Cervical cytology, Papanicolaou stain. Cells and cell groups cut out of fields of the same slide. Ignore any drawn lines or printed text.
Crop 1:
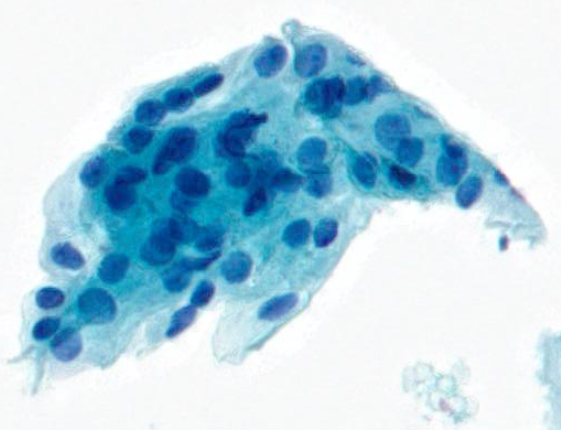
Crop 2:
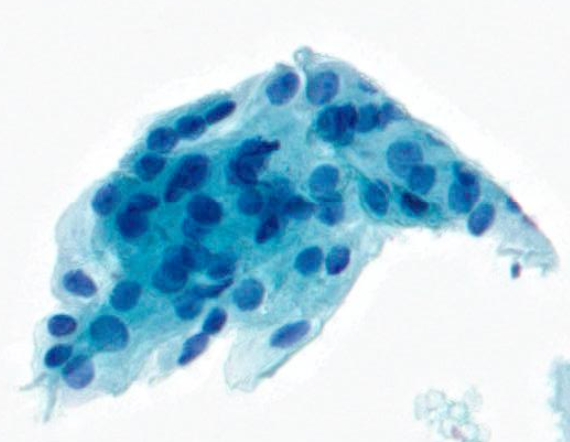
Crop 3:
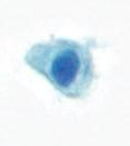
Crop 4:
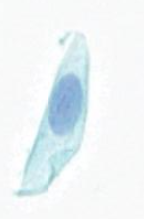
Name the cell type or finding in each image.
Crop 1: squamous metaplasia
Crop 2: squamous metaplasia
Crop 3: squamous metaplasia
Crop 4: squamous metaplasia